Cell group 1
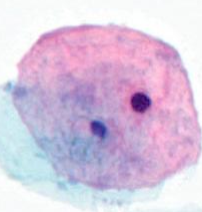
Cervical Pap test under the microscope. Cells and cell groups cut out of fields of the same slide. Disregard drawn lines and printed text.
The finding here is superficial squamous cell(s).
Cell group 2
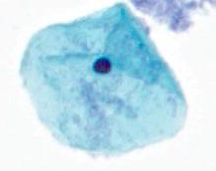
Intermediate squamous cell(s). Category: normal cellular component.
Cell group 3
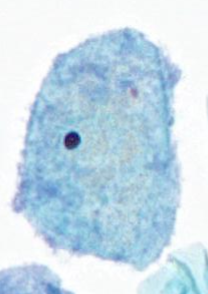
Shift in flora suggestive of bacterial vaginosis.
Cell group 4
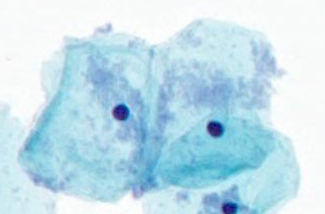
This shows shift in flora suggestive of bacterial vaginosis.
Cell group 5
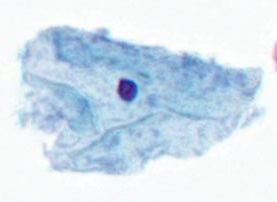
Interpretation: shift in flora suggestive of bacterial vaginosis.